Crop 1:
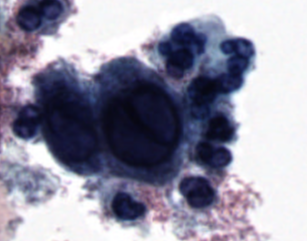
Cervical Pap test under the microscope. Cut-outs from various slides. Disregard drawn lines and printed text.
This shows cell(s) infected with herpes simplex virus (HSV).
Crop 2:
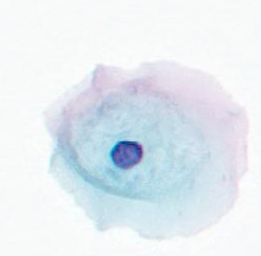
Intermediate squamous cell(s).
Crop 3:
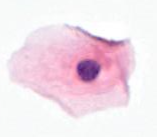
Superficial squamous cell(s).
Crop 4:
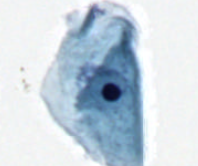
Interpretation: superficial squamous cell(s).
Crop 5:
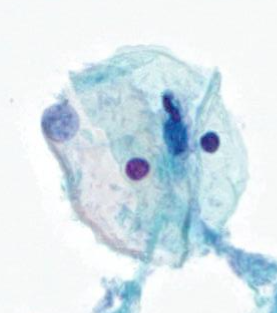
Read as superficial squamous cell(s).